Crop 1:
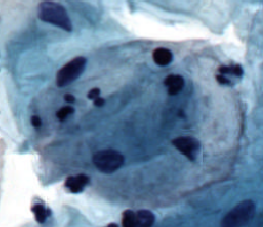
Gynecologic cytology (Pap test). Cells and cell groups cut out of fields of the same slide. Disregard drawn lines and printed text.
Read as intermediate squamous cell(s).
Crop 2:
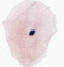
Superficial squamous cell(s). Category: normal cellular component.
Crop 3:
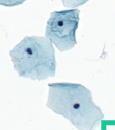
Seen here: intermediate squamous cell(s) (category: normal cellular component).
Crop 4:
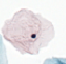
Superficial squamous cell(s).
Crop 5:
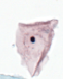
Interpretation: superficial squamous cell(s).
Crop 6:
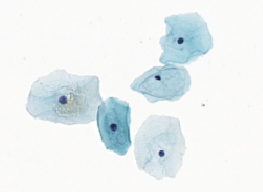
Interpretation: superficial squamous cell(s).
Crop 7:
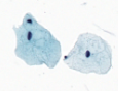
This shows superficial squamous cell(s).
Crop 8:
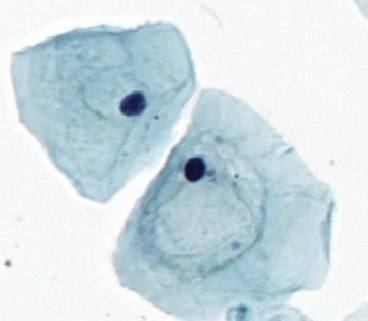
Seen here: superficial squamous cell(s) (category: normal cellular component).